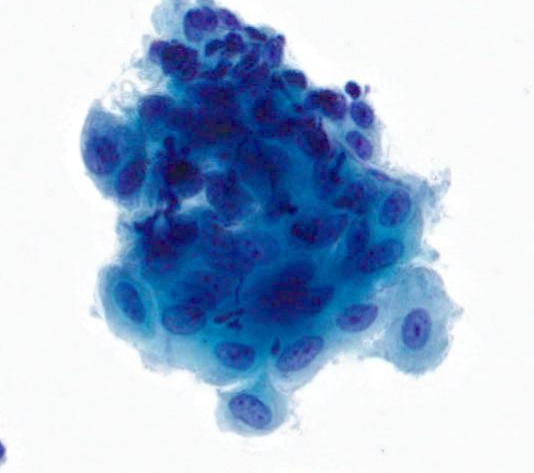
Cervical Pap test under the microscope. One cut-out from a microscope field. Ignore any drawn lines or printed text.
Read as squamous metaplasia.